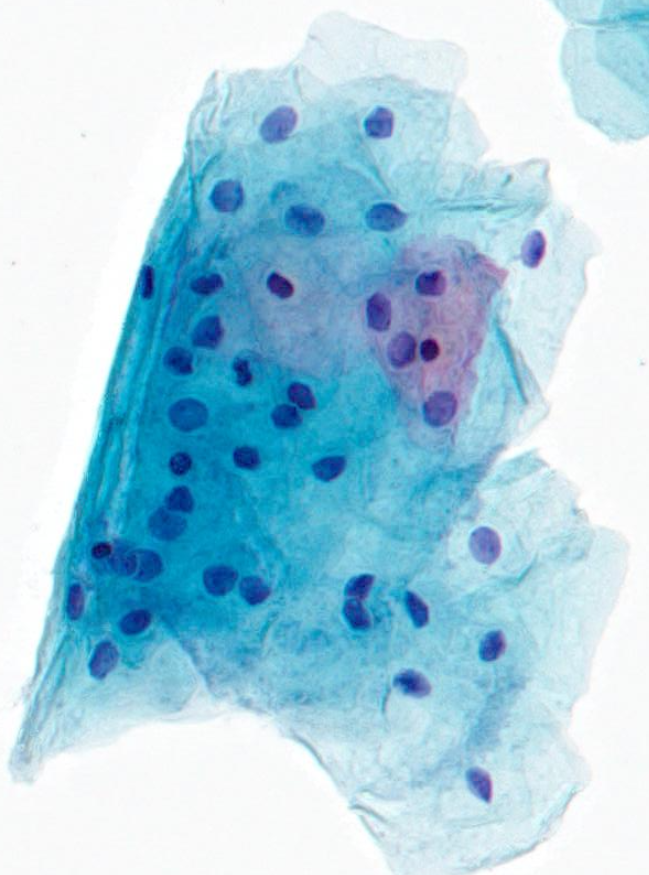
Cervical Pap test under the microscope.
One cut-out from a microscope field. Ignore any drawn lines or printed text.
Intermediate squamous cell(s).